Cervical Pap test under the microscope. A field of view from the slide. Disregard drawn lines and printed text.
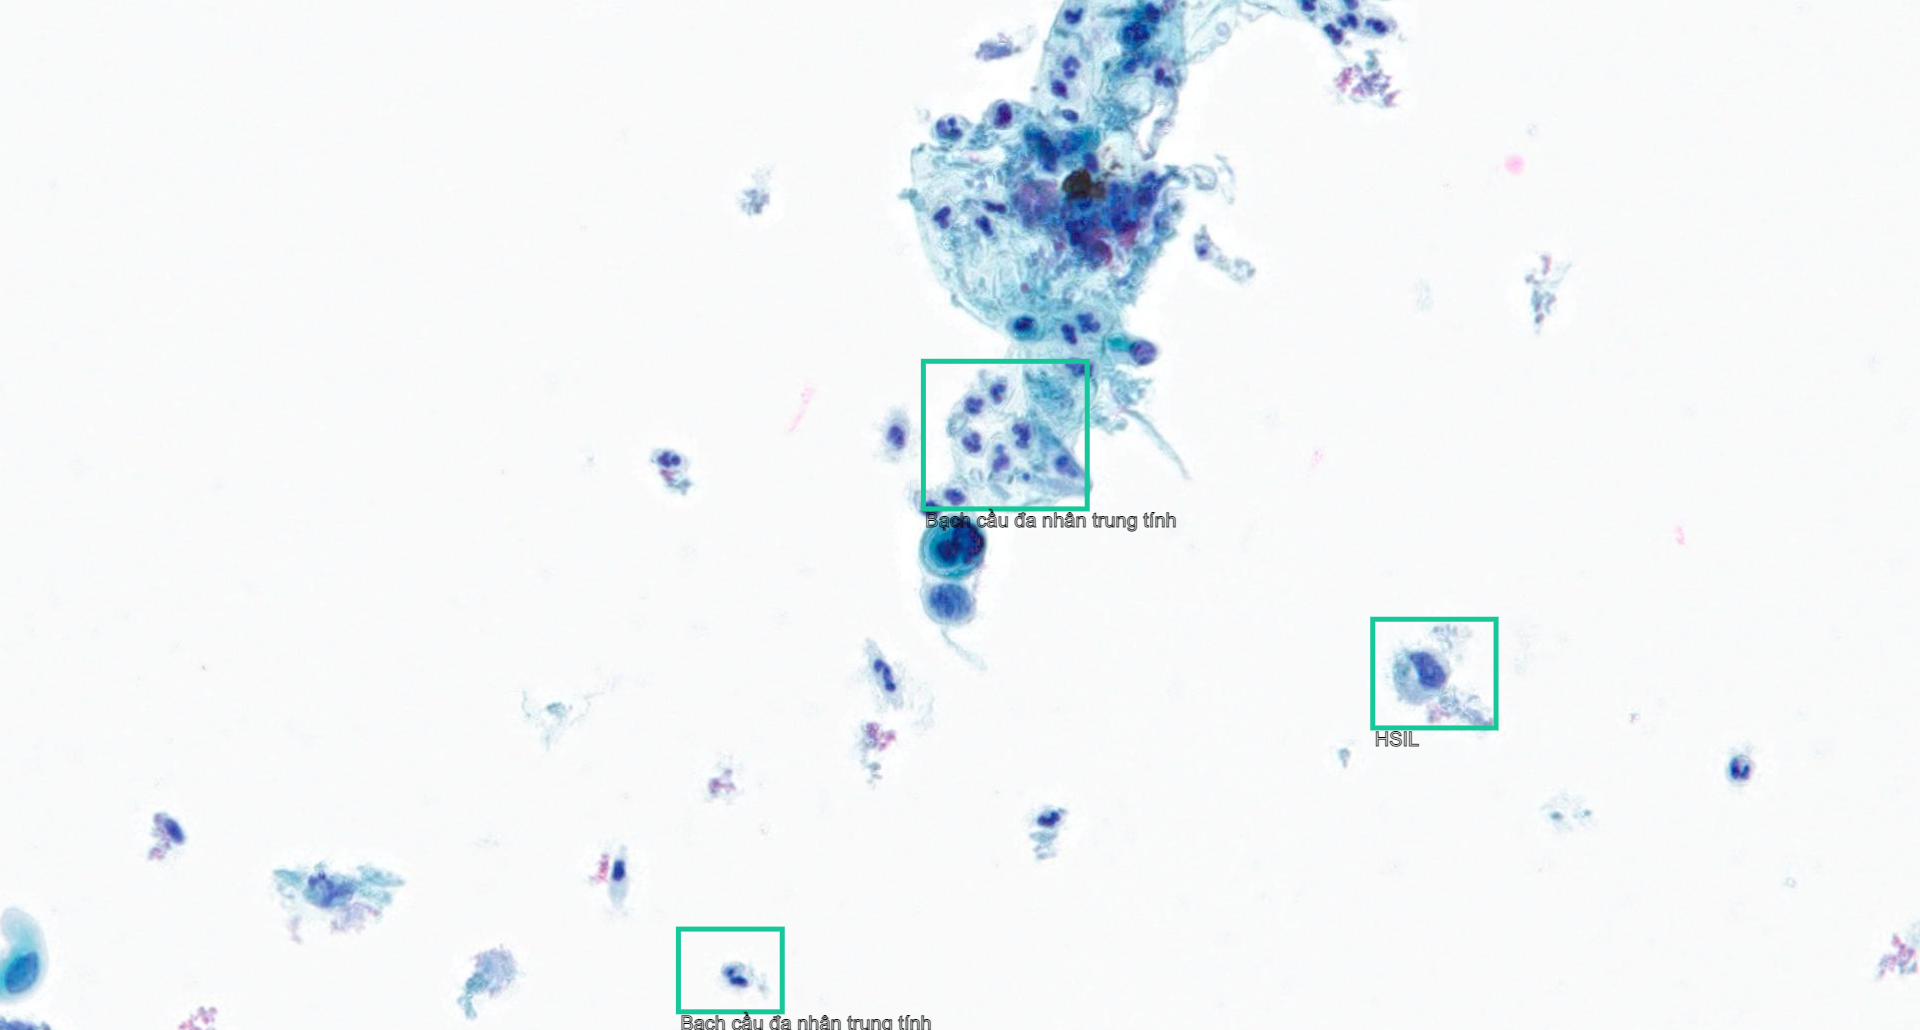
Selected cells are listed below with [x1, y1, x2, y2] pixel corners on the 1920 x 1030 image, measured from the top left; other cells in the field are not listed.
1. Neutrophil(s): [612, 429, 737, 496]
2. Neutrophil(s): [678, 929, 782, 1012]
3. Neutrophil(s): [923, 361, 1087, 509]
4. Neutrophil(s): [1715, 723, 1780, 807]